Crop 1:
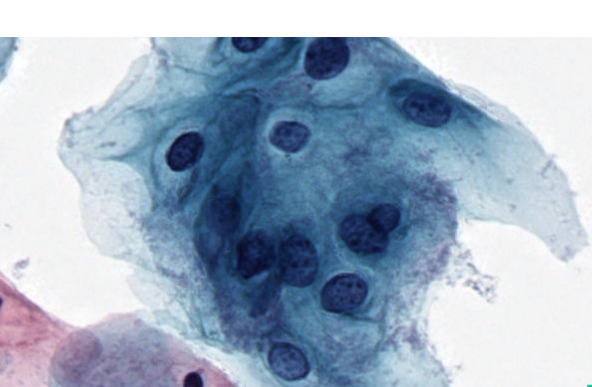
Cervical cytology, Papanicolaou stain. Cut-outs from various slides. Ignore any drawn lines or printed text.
Intermediate squamous cell(s).
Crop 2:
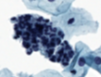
The finding here is neutrophil(s).
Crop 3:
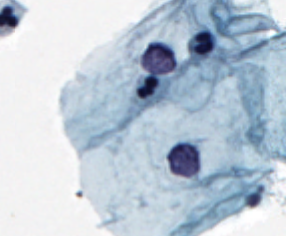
This shows intermediate squamous cell(s).